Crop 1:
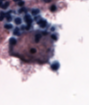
Gynecologic cytology (Pap test).
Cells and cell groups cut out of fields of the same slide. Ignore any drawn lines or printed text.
Finding: Gardnerella vaginalis (shift in flora suggestive of bacterial vaginosis)
Category: organism
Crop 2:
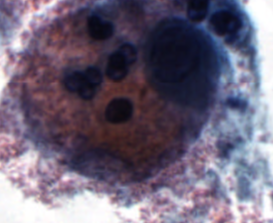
Finding: Gardnerella vaginalis (shift in flora suggestive of bacterial vaginosis)
Category: organism